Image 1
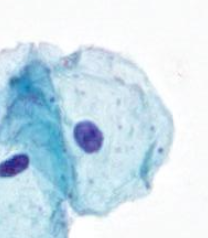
Cervical Pap test under the microscope.
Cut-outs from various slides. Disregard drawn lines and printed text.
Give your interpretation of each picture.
Intermediate squamous cell(s).
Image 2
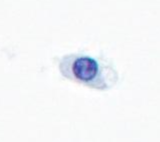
Interpretation: histiocyte(s).
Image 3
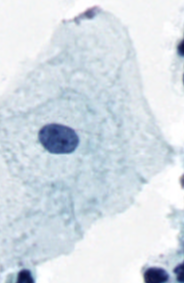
Interpretation: intermediate squamous cell(s).